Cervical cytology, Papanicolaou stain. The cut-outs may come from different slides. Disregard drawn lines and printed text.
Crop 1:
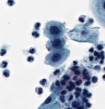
Parabasal cell(s).
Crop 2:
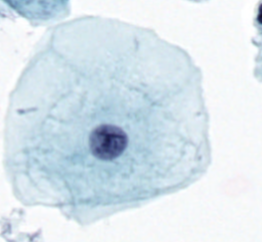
Seen here: intermediate squamous cell(s) (category: normal cellular component).
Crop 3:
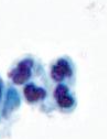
The finding here is neutrophil(s).
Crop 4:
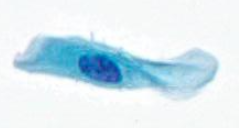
Seen here: squamous metaplasia (category: non-neoplastic finding).
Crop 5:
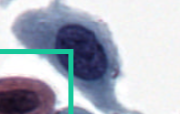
Interpretation: high-grade squamous intraepithelial lesion (HSIL).